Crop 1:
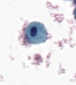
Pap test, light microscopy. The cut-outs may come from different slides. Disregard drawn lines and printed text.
Interpretation: squamous metaplasia.
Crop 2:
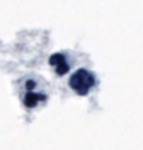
This shows neutrophil(s).
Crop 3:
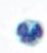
Interpretation: neutrophil(s).
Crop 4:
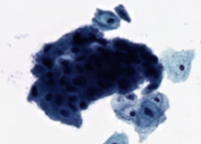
The finding here is HSIL.
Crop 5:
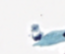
This shows Trichomonas vaginalis.
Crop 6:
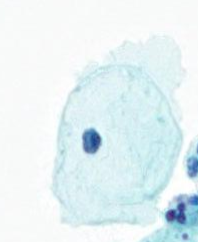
Intermediate squamous cell(s). Category: normal cellular component.